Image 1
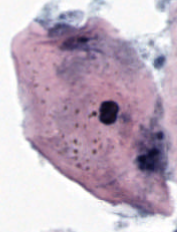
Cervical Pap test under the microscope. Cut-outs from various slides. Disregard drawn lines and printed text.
Finding: superficial squamous cell(s)
Category: normal cellular component
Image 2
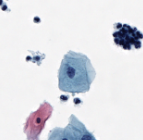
Finding: intermediate squamous cell(s)
Category: normal cellular component
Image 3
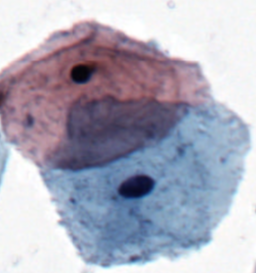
Finding: shift in flora suggestive of bacterial vaginosis
Category: organism
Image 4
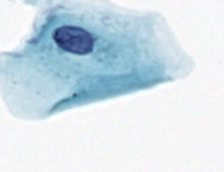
Finding: intermediate squamous cell(s)
Category: normal cellular component
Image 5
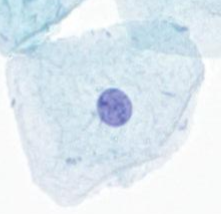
Finding: intermediate squamous cell(s)
Category: normal cellular component